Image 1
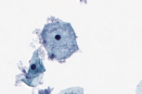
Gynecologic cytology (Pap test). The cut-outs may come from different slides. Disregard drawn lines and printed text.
Finding: shift in flora suggestive of bacterial vaginosis
Category: organism
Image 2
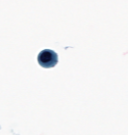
Finding: squamous metaplasia
Category: non-neoplastic finding
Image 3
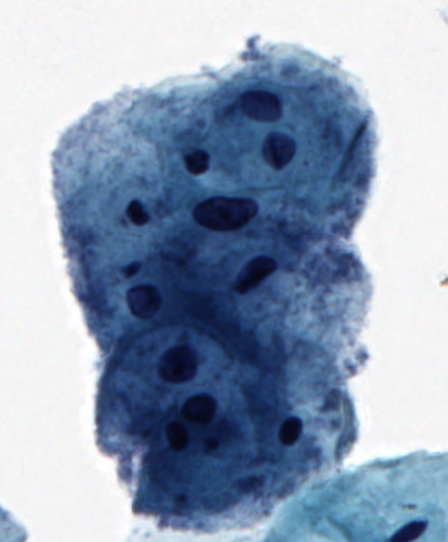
Finding: intermediate squamous cell(s)
Category: normal cellular component
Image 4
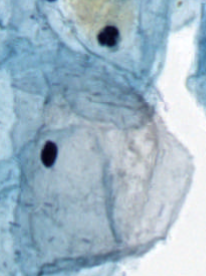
Finding: superficial squamous cell(s)
Category: normal cellular component
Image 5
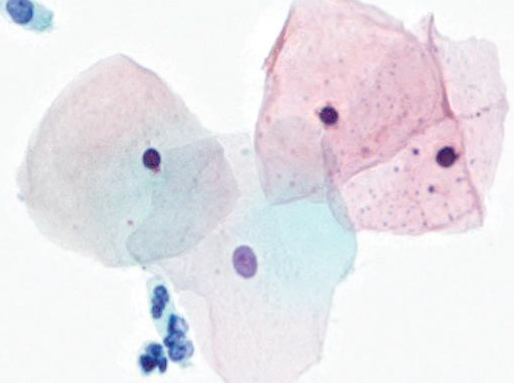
Finding: superficial squamous cell(s)
Category: normal cellular component